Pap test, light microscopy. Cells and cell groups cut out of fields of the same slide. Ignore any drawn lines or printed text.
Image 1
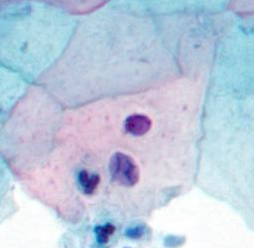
The finding here is superficial squamous cell(s).
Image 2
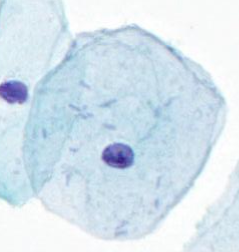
Intermediate squamous cell(s). Category: normal cellular component.
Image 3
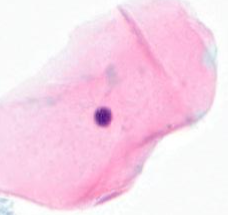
Seen here: superficial squamous cell(s) (category: normal cellular component).